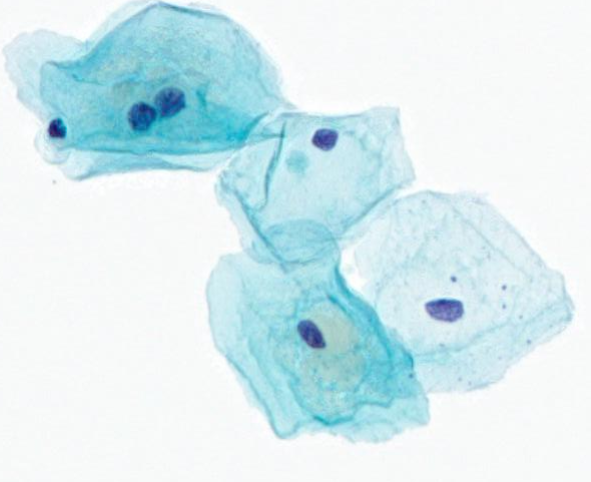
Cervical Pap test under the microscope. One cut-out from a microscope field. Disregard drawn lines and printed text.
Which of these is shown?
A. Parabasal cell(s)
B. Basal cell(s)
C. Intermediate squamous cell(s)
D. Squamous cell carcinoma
C. Intermediate squamous cell(s)